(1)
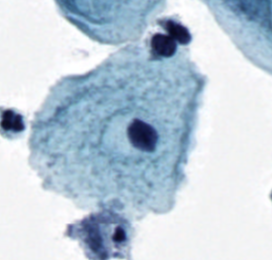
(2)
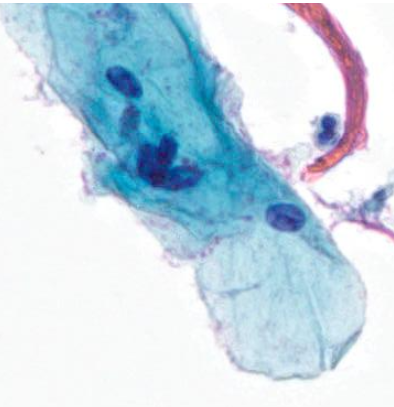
Cervical cytology, Papanicolaou stain.
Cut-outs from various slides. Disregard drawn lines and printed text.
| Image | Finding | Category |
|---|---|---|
| 1 | intermediate squamous cell(s) | normal cellular component |
| 2 | intermediate squamous cell(s) | normal cellular component |